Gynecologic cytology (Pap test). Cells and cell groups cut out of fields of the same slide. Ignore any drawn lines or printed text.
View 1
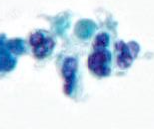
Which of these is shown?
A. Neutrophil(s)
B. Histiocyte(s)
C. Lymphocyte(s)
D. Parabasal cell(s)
A. Neutrophil(s)
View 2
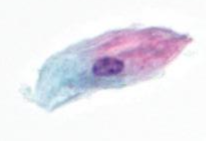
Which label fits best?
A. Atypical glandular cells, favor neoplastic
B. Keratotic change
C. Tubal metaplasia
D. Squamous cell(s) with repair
B. Keratotic change
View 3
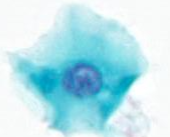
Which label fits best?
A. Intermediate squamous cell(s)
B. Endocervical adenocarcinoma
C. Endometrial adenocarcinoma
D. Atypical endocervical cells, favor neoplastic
A. Intermediate squamous cell(s)